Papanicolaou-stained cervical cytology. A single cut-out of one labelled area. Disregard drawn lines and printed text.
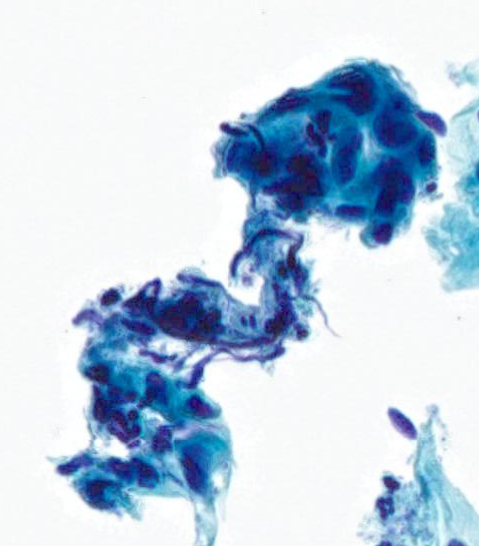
Interpretation: squamous metaplasia.